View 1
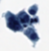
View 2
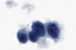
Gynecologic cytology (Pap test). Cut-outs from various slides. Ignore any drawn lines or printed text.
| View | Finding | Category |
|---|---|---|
| 1 | endocervical cell(s) | normal cellular component |
| 2 | HSIL | epithelial cell abnormality, squamous |